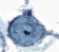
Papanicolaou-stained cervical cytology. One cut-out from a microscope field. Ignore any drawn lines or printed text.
Interpretation: shift in flora suggestive of bacterial vaginosis.